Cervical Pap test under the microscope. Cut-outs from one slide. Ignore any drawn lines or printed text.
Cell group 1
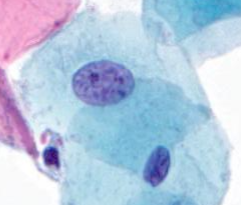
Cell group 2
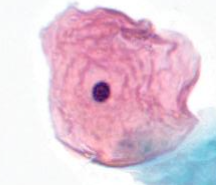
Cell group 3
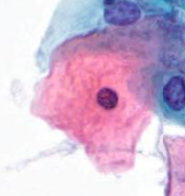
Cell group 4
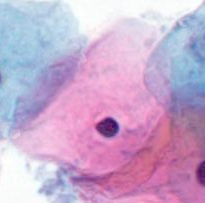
Cell group 1: low-grade squamous intraepithelial lesion (LSIL)
Cell group 2: superficial squamous cell(s)
Cell group 3: low-grade squamous intraepithelial lesion (LSIL)
Cell group 4: superficial squamous cell(s)